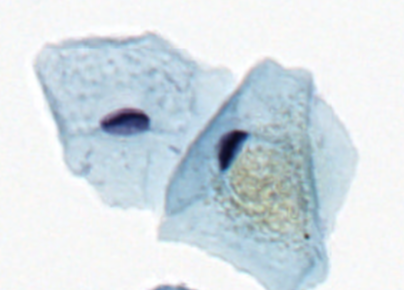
Cervical Pap test under the microscope.
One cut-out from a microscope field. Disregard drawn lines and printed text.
Interpretation: superficial squamous cell(s).